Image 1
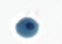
Cervical Pap test under the microscope.
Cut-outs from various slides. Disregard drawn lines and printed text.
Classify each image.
Read as parabasal cell(s).
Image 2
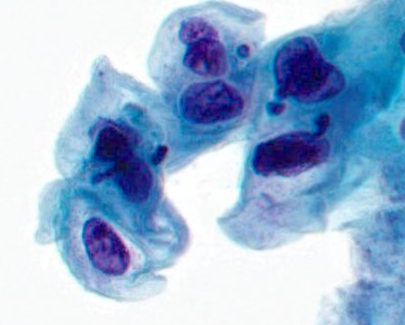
This shows high-grade squamous intraepithelial lesion (HSIL).
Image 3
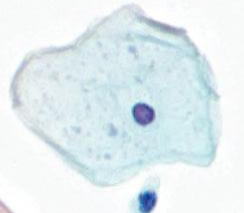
Read as superficial squamous cell(s).
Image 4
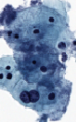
Seen here: atypical squamous cells, cannot exclude HSIL (ASC-H) (category: epithelial cell abnormality, squamous).
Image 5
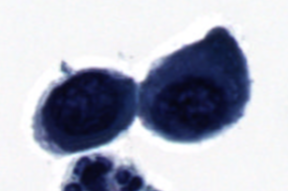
High-grade squamous intraepithelial lesion (HSIL). Category: epithelial cell abnormality, squamous.
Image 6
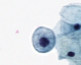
Seen here: parabasal cell(s) (category: normal cellular component).